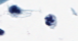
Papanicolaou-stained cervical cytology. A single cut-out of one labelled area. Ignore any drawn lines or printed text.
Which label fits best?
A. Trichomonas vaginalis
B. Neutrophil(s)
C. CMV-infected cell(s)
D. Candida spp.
B. Neutrophil(s)